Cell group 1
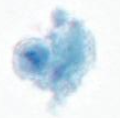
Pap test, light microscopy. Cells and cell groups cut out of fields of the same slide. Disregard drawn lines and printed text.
Trichomonas vaginalis. Category: organism.
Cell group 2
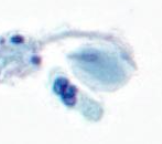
Trichomonas vaginalis. Category: organism.
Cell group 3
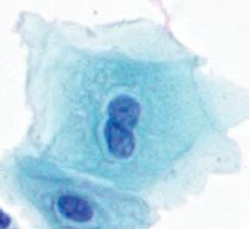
Seen here: intermediate squamous cell(s) (category: normal cellular component).
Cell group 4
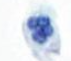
Interpretation: neutrophil(s).
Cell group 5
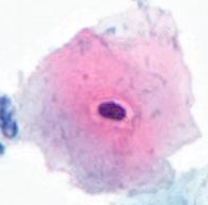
The finding here is superficial squamous cell(s).
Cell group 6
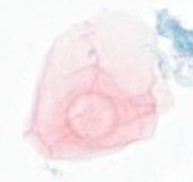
Superficial squamous cell(s).